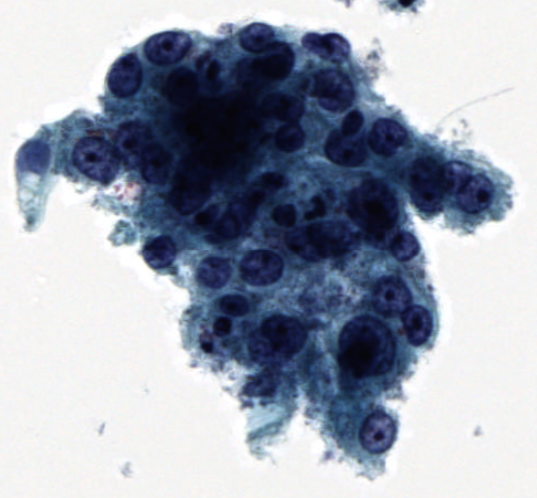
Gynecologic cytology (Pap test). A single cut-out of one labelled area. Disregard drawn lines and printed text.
Read as squamous cell carcinoma (SCC).